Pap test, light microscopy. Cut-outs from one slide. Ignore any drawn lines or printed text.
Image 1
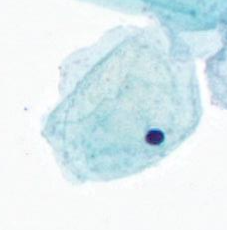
The finding here is superficial squamous cell(s).
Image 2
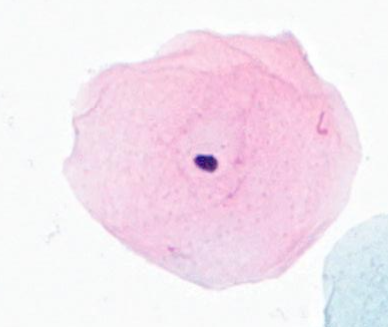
This shows superficial squamous cell(s).
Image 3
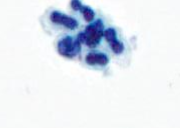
The finding here is neutrophil(s).
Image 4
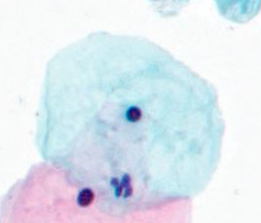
The finding here is superficial squamous cell(s).
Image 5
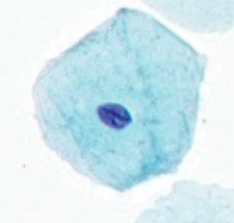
Intermediate squamous cell(s).